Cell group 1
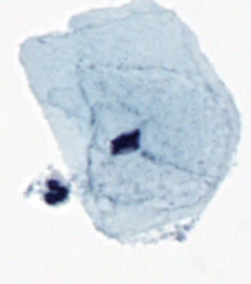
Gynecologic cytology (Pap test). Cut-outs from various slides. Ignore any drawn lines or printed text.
The finding here is superficial squamous cell(s).
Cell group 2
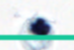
Interpretation: polymorphonuclear neutrophil(s).
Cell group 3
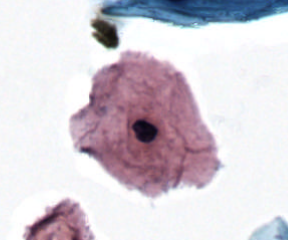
This shows superficial squamous cell(s).
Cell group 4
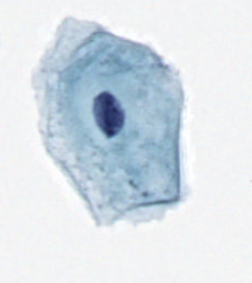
Intermediate squamous cell(s).
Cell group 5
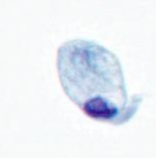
Seen here: endocervical glandular cell(s) (category: normal cellular component).
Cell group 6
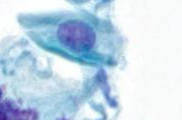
Read as squamous metaplasia.